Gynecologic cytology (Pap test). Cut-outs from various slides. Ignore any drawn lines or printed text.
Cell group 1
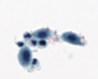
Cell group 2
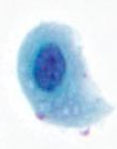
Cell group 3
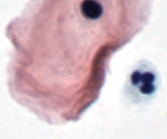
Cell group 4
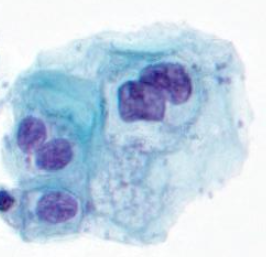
Cell group 1: parabasal cell(s)
Cell group 2: squamous metaplasia
Cell group 3: superficial squamous cell(s)
Cell group 4: LSIL